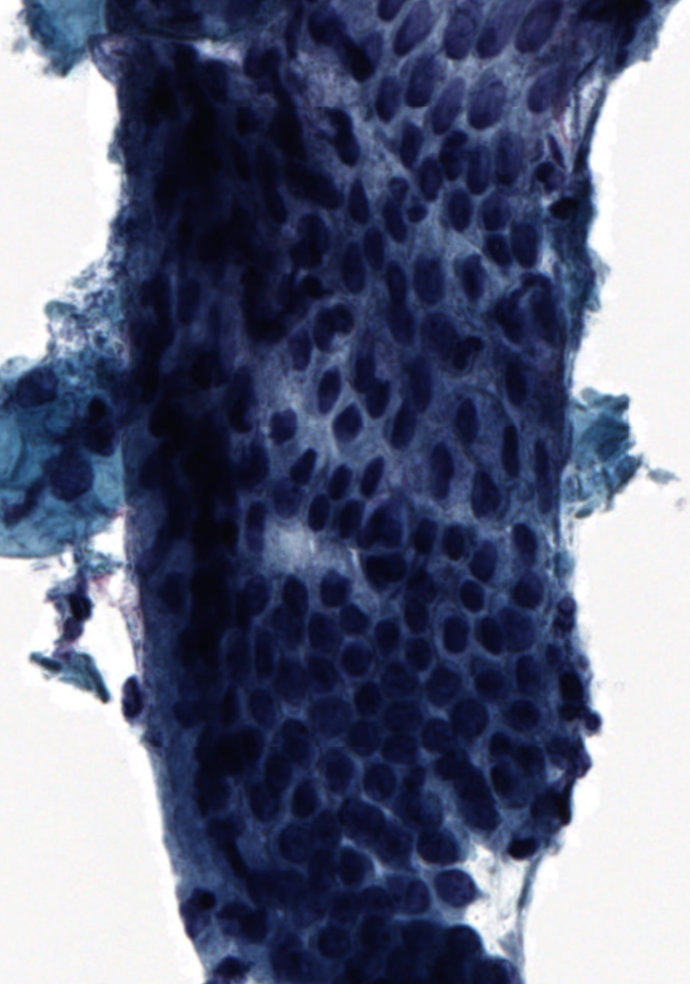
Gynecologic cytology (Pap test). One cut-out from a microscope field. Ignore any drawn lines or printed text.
This shows endocervical cell(s).